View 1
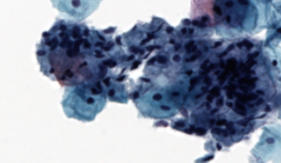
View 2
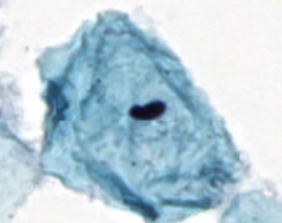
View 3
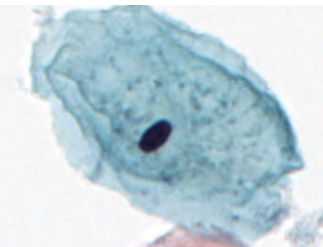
Papanicolaou-stained cervical cytology.
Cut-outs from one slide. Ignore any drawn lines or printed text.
View 1: endocervical glandular cell(s)
View 2: superficial squamous cell(s)
View 3: superficial squamous cell(s)